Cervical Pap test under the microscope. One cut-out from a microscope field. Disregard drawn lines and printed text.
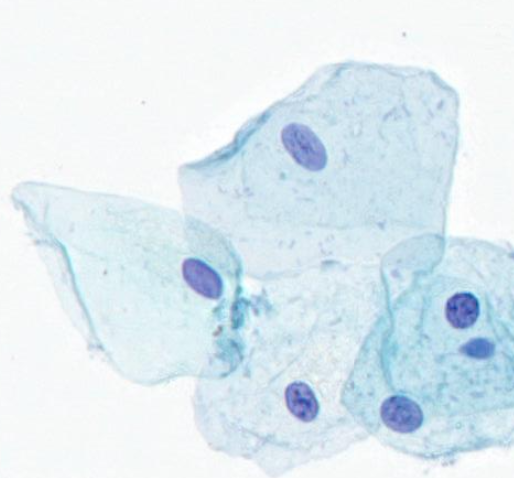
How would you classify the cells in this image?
This shows intermediate squamous cell(s).